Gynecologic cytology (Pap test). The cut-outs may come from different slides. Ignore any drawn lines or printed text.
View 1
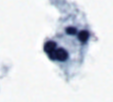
Finding: neutrophil(s)
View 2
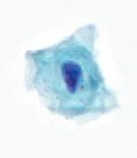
Finding: intermediate squamous cell(s)
Category: normal cellular component
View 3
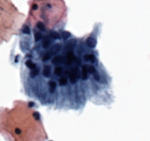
Finding: endocervical cell(s)
Category: normal cellular component